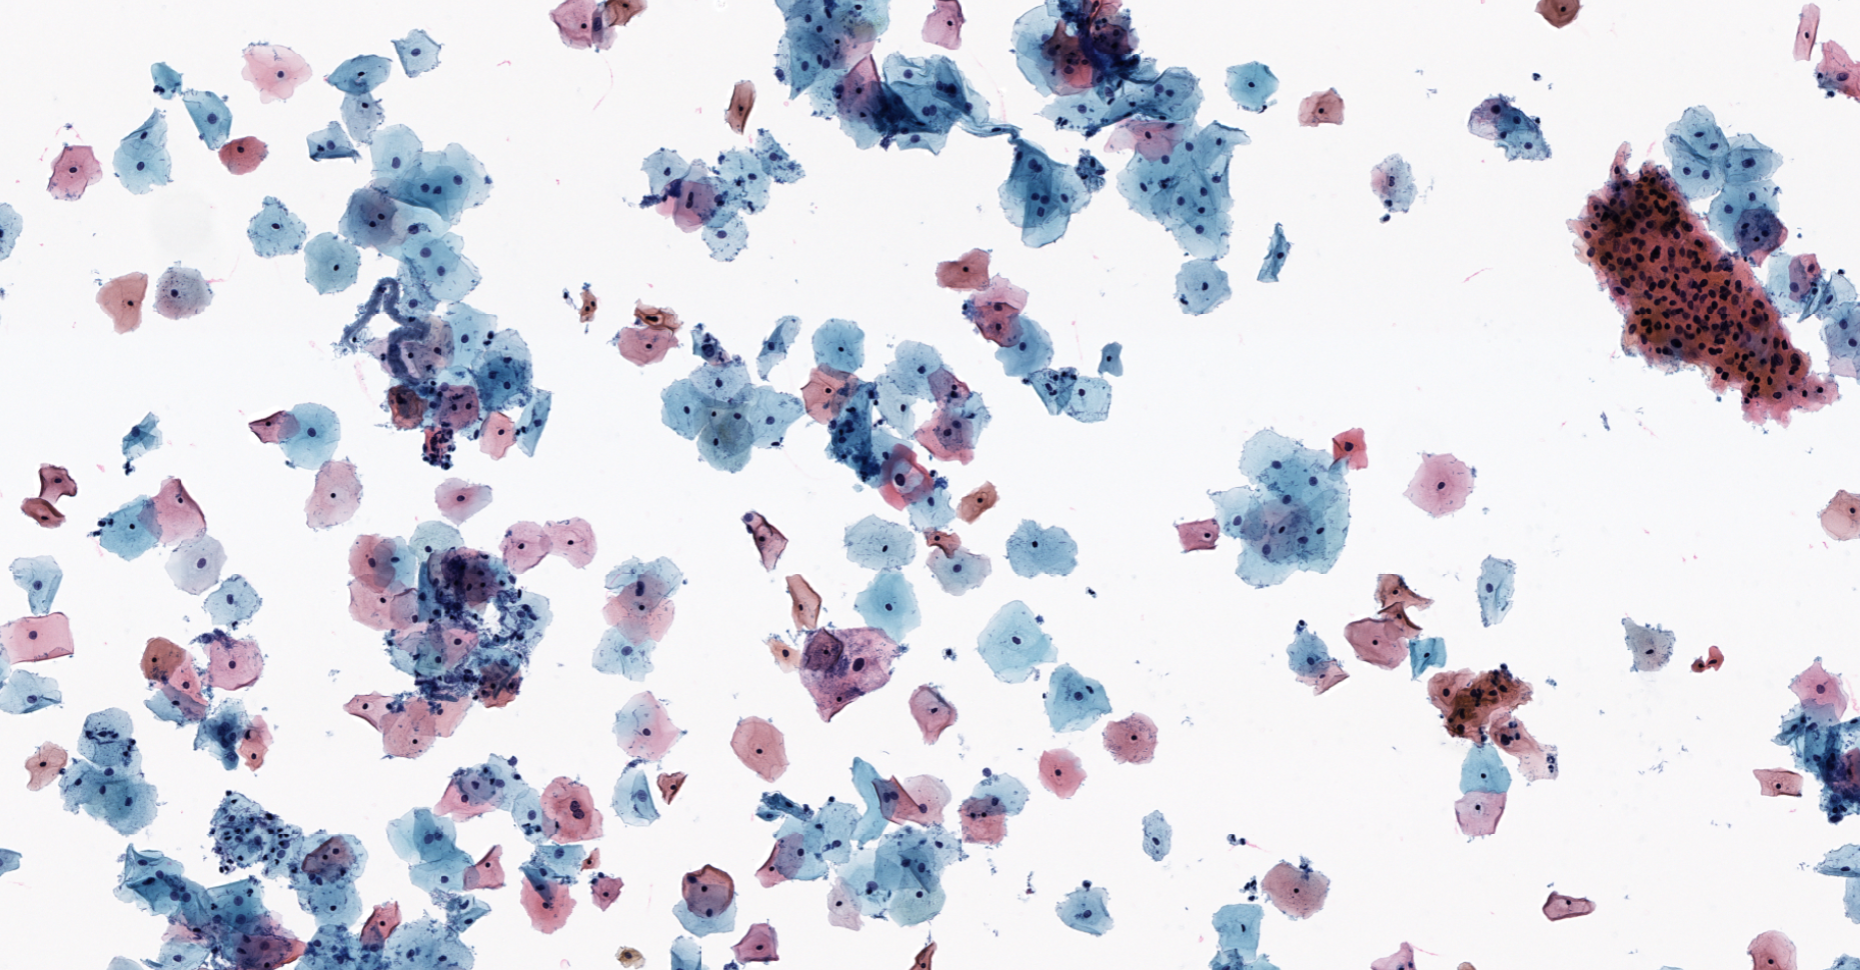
Cervical Pap test under the microscope.
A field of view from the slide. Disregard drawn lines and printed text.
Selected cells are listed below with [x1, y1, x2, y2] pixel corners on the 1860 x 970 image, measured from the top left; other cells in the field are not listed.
1. Low-grade squamous intraepithelial lesion (LSIL): [865, 418, 955, 539]